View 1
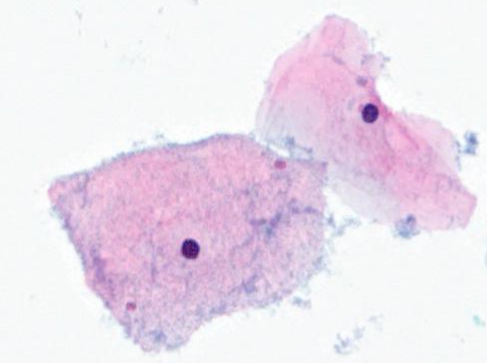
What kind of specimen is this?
Cervical Pap test under the microscope.
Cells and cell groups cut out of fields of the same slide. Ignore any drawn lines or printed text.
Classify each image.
Superficial squamous cell(s).
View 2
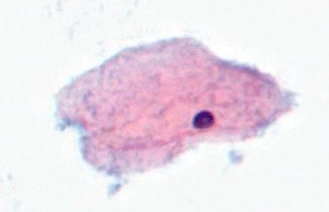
Read as superficial squamous cell(s).
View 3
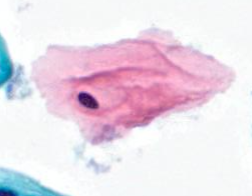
This shows superficial squamous cell(s).
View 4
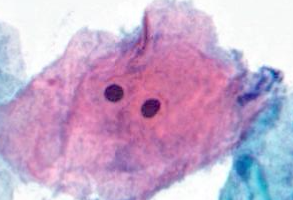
Superficial squamous cell(s). Category: normal cellular component.